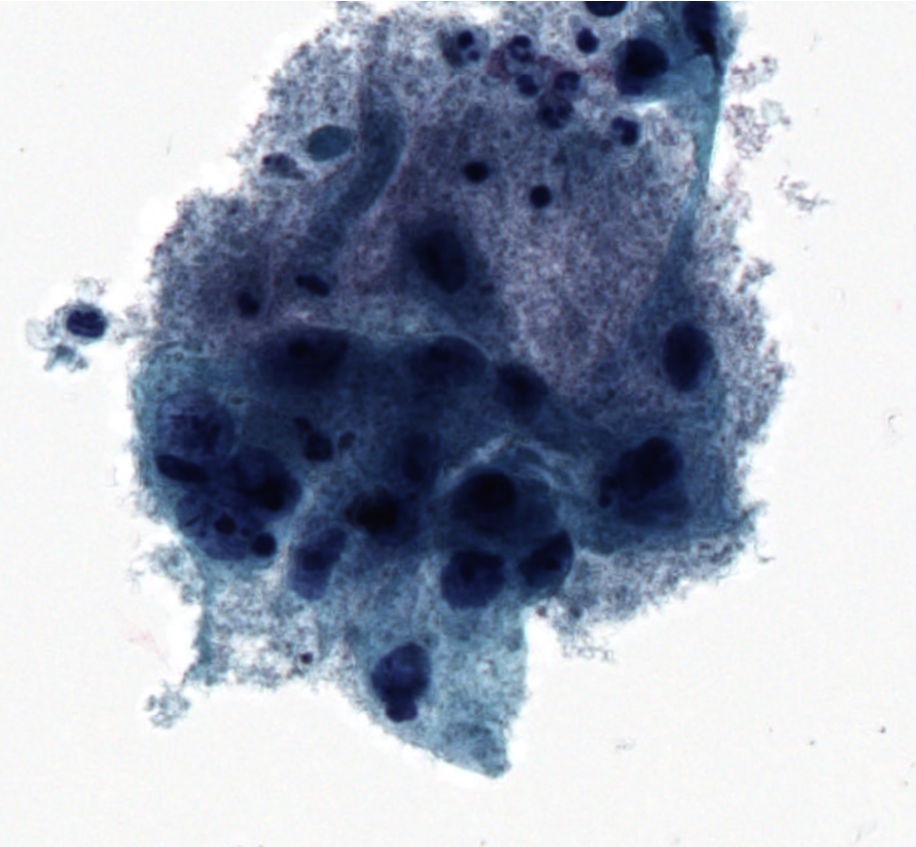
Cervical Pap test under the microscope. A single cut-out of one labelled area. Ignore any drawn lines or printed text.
Squamous metaplasia. Category: non-neoplastic finding.